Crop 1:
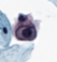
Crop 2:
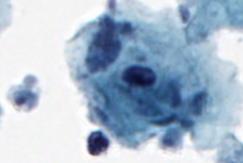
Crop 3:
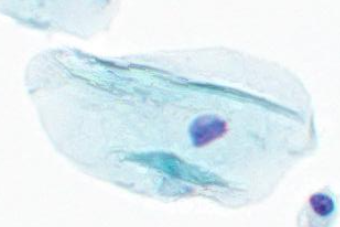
Papanicolaou-stained cervical cytology.
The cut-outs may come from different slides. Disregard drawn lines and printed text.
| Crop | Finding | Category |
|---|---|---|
| 1 | LSIL | epithelial cell abnormality, squamous |
| 2 | intermediate squamous cell(s) | normal cellular component |
| 3 | intermediate squamous cell(s) | normal cellular component |